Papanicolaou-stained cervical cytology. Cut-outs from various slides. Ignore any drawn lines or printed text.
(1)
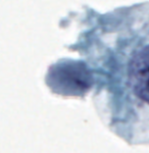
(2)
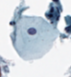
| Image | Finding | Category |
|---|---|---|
| 1 | Trichomonas vaginalis | organism |
| 2 | intermediate squamous cell(s) | normal cellular component |